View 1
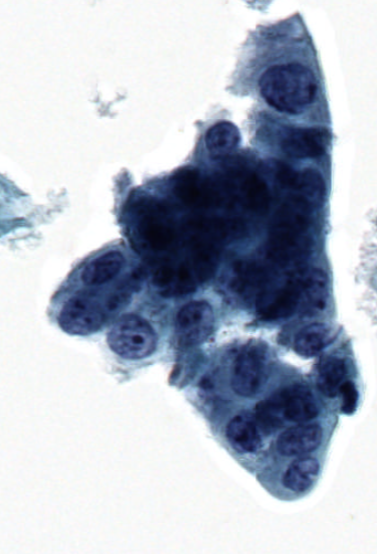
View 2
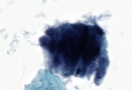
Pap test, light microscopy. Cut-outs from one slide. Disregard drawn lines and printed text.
View 1: atypical glandular cells, favor neoplastic
View 2: atypical endocervical cells, favor neoplastic